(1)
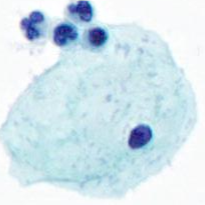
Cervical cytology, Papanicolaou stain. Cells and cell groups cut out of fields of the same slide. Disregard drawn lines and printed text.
{"finding": "intermediate squamous cell(s)", "category": "normal cellular component"}
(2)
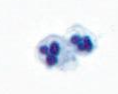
{"finding": "neutrophil(s)"}
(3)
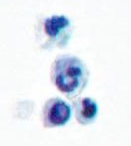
{"finding": "neutrophil(s)"}
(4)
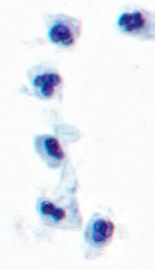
{"finding": "neutrophil(s)"}
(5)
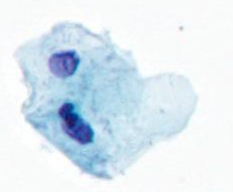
{"finding": "intermediate squamous cell(s)", "category": "normal cellular component"}